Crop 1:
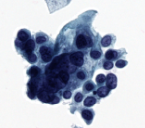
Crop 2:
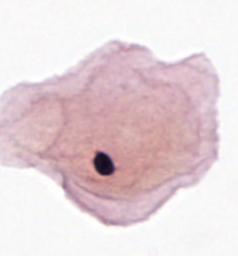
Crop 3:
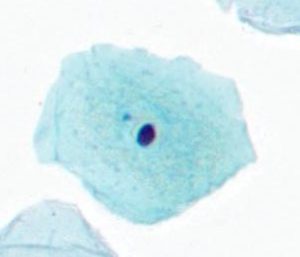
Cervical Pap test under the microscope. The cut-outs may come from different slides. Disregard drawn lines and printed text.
Crop 1: high-grade squamous intraepithelial lesion (HSIL)
Crop 2: superficial squamous cell(s)
Crop 3: superficial squamous cell(s)